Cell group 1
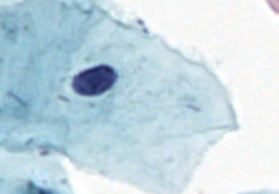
Pap test, light microscopy.
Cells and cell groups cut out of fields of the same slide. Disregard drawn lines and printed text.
This shows intermediate squamous cell(s).
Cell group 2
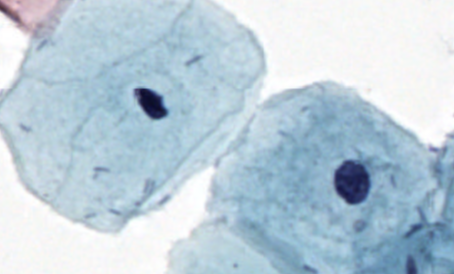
Intermediate squamous cell(s).
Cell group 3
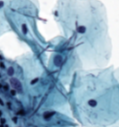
Candida spp.
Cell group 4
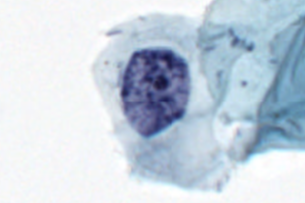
LSIL. Category: epithelial cell abnormality, squamous.
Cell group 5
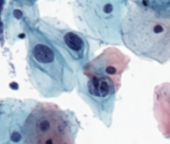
Seen here: LSIL (category: epithelial cell abnormality, squamous).
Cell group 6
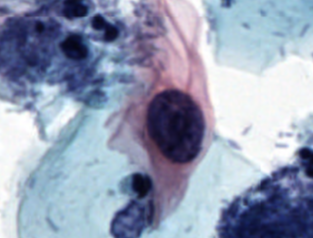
This shows LSIL.